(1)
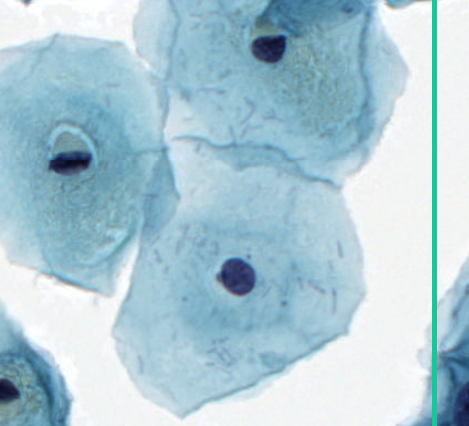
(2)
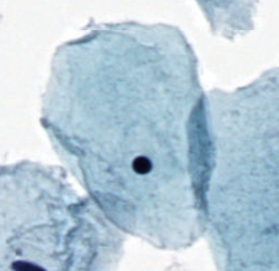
Pap test, light microscopy.
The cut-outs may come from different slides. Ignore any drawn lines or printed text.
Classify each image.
Image 1: intermediate squamous cell(s)
Image 2: superficial squamous cell(s)